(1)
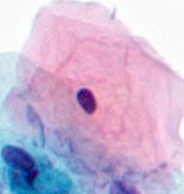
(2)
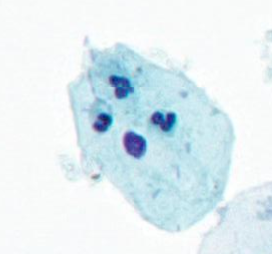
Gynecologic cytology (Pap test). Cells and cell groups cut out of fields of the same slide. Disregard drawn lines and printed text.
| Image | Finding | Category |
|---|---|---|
| 1 | superficial squamous cell(s) | normal cellular component |
| 2 | intermediate squamous cell(s) | normal cellular component |